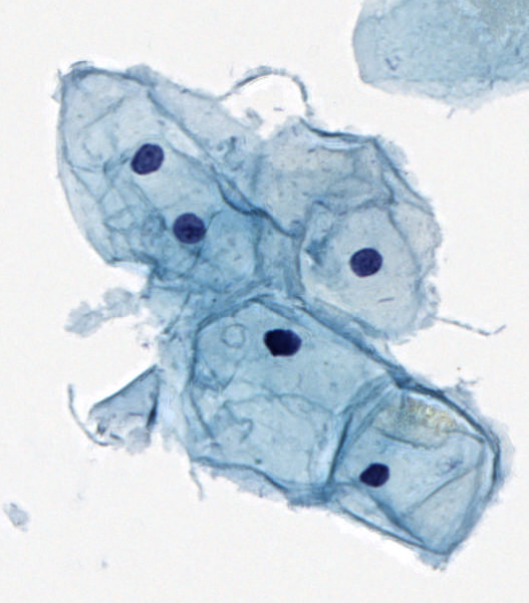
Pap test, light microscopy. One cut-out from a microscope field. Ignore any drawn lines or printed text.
Finding: intermediate squamous cell(s)
Category: normal cellular component